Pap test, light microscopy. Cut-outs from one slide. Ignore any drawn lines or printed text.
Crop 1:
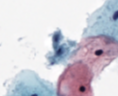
Finding: Trichomonas vaginalis
Category: organism
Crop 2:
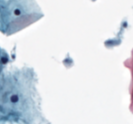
Finding: Trichomonas vaginalis
Category: organism
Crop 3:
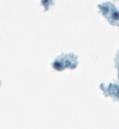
Finding: Trichomonas vaginalis
Category: organism